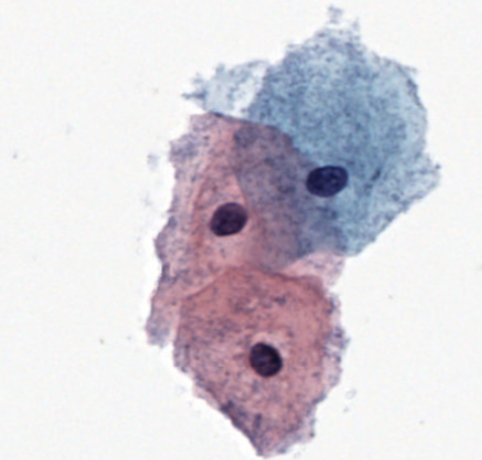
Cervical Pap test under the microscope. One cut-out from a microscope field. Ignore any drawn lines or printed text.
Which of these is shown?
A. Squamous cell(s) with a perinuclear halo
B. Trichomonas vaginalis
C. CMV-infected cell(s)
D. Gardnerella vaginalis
D. Gardnerella vaginalis